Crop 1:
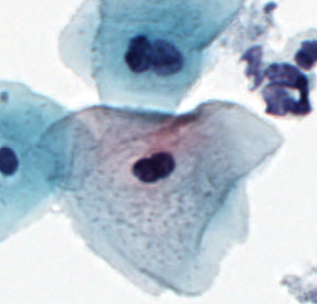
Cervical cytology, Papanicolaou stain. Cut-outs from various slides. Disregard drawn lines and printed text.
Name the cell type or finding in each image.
Seen here: intermediate squamous cell(s) (category: normal cellular component).
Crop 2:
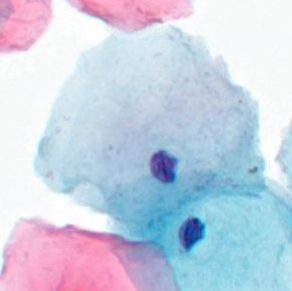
Interpretation: intermediate squamous cell(s).
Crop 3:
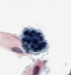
The finding here is polymorphonuclear neutrophil(s).